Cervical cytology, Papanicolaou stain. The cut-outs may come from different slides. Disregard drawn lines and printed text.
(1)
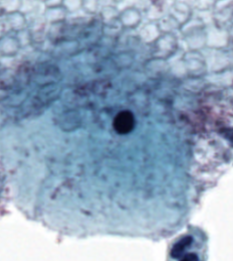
Superficial squamous cell(s). Category: normal cellular component.
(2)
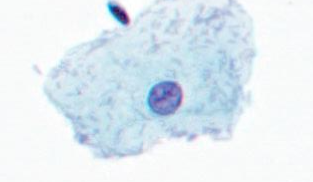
This shows intermediate squamous cell(s).
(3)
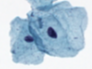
Interpretation: intermediate squamous cell(s).
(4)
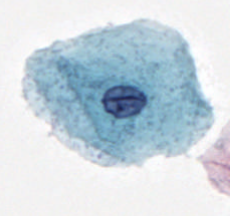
Intermediate squamous cell(s). Category: normal cellular component.
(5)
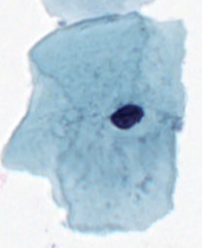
Intermediate squamous cell(s). Category: normal cellular component.
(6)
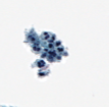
Polymorphonuclear neutrophil(s).